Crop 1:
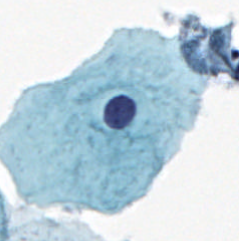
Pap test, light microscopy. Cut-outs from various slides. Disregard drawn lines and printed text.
The finding here is intermediate squamous cell(s).
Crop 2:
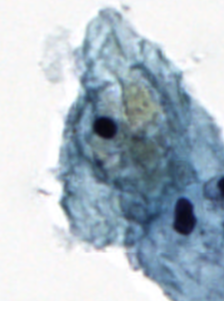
Seen here: superficial squamous cell(s) (category: normal cellular component).
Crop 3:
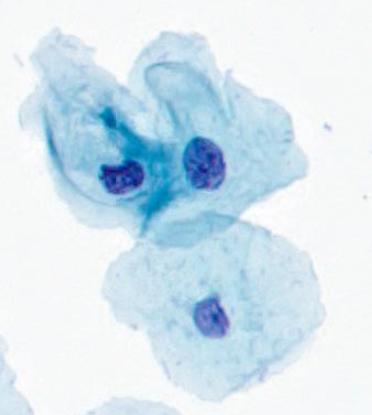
Atypical squamous cells of undetermined significance (ASC-US). Category: epithelial cell abnormality, squamous.
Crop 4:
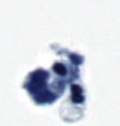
Interpretation: neutrophil(s).
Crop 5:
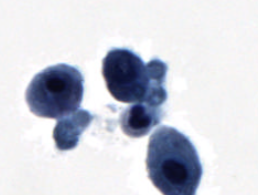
Parabasal cell(s).